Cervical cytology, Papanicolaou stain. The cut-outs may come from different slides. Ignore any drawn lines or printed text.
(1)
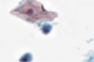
Finding: Trichomonas vaginalis
Category: organism
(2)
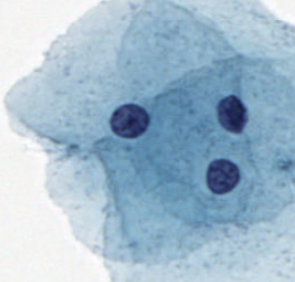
Finding: intermediate squamous cell(s)
Category: normal cellular component
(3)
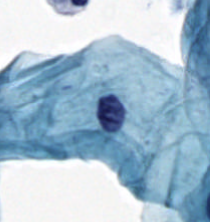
Finding: intermediate squamous cell(s)
Category: normal cellular component